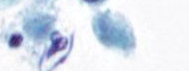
Pap test, light microscopy.
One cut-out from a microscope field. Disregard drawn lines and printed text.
{"finding": "Trichomonas vaginalis", "category": "organism"}